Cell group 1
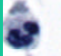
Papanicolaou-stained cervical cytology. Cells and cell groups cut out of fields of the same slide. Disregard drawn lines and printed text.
Polymorphonuclear neutrophil(s).
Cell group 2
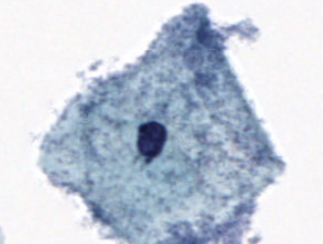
This shows Gardnerella vaginalis (shift in flora suggestive of bacterial vaginosis).
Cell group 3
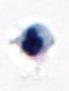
This shows polymorphonuclear neutrophil(s).
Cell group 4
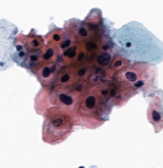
The finding here is low-grade squamous intraepithelial lesion (LSIL).
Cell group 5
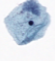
Superficial squamous cell(s).
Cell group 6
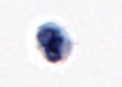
Polymorphonuclear neutrophil(s).